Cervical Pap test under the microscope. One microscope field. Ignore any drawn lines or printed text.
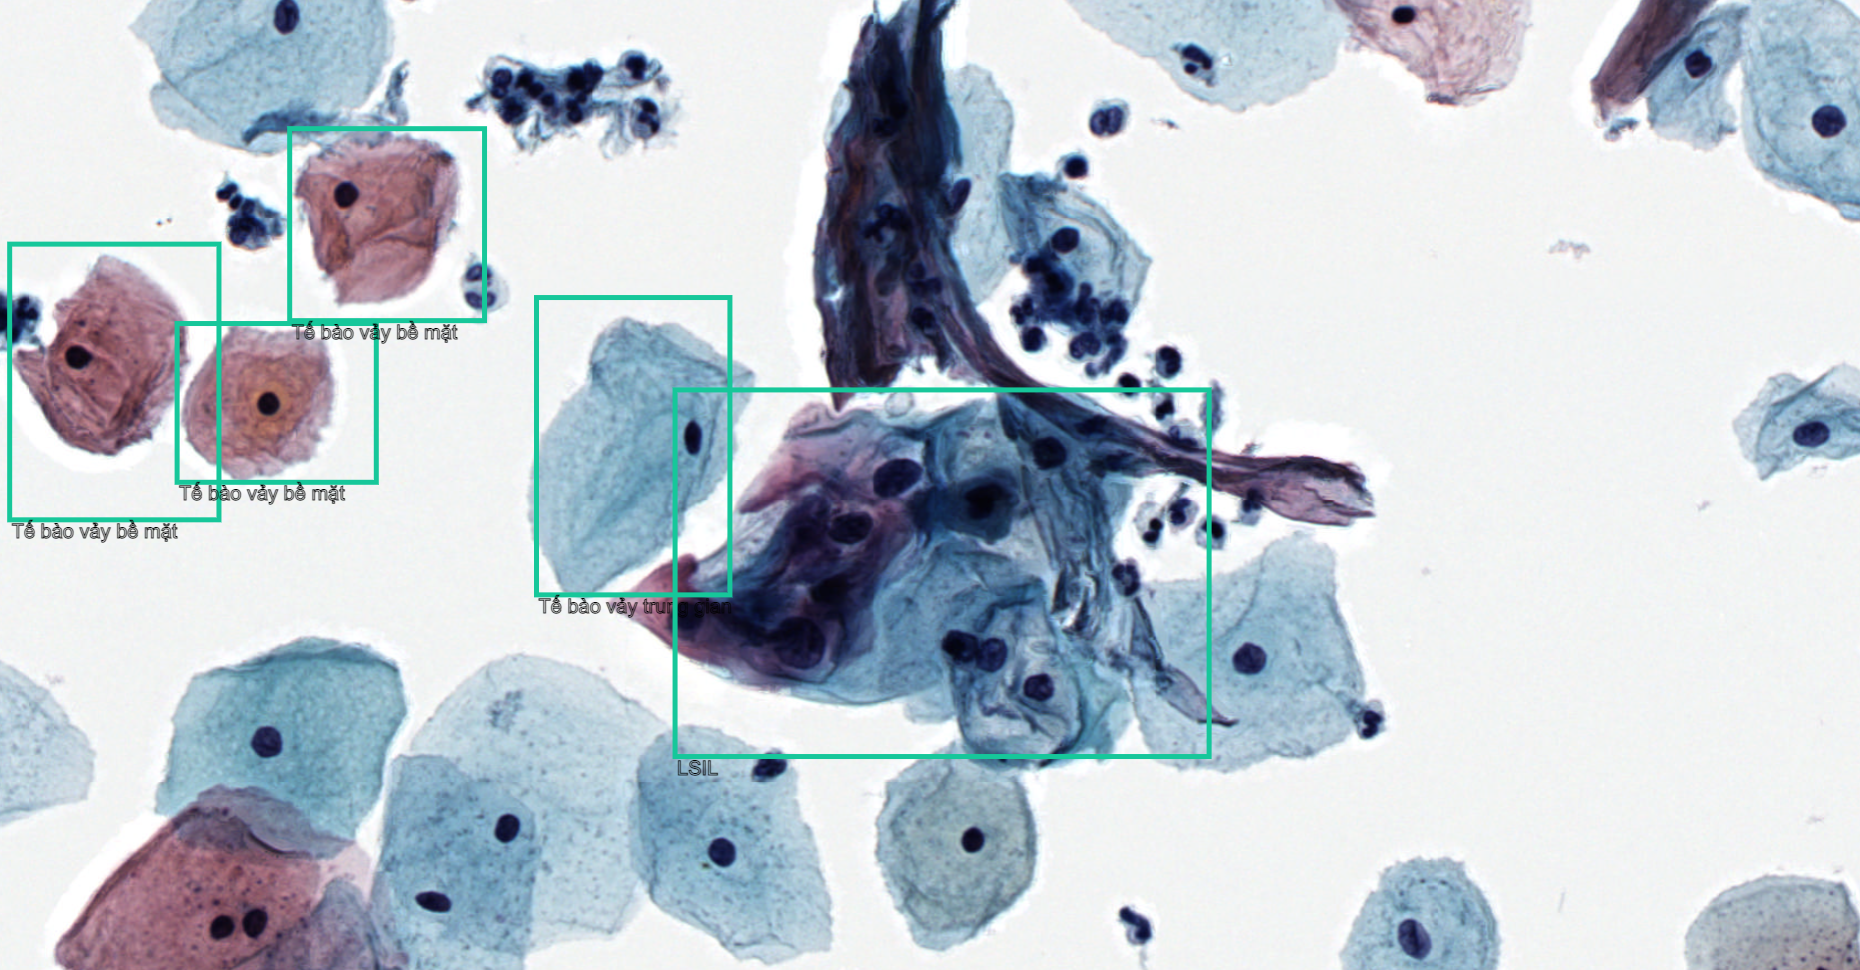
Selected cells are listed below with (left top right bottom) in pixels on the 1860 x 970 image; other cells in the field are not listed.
Superficial squamous cell(s) at (10 244 219 520)
Intermediate squamous cell(s) at (127 615 418 876)
Superficial squamous cell(s) at (177 324 376 482)
Superficial squamous cell(s) at (290 129 485 321)
Intermediate squamous cell(s) at (379 655 851 954)
Low-grade squamous intraepithelial lesion (LSIL) at (675 390 1209 757)
Intermediate squamous cell(s) at (819 716 1058 970)
Intermediate squamous cell(s) at (1088 530 1447 803)